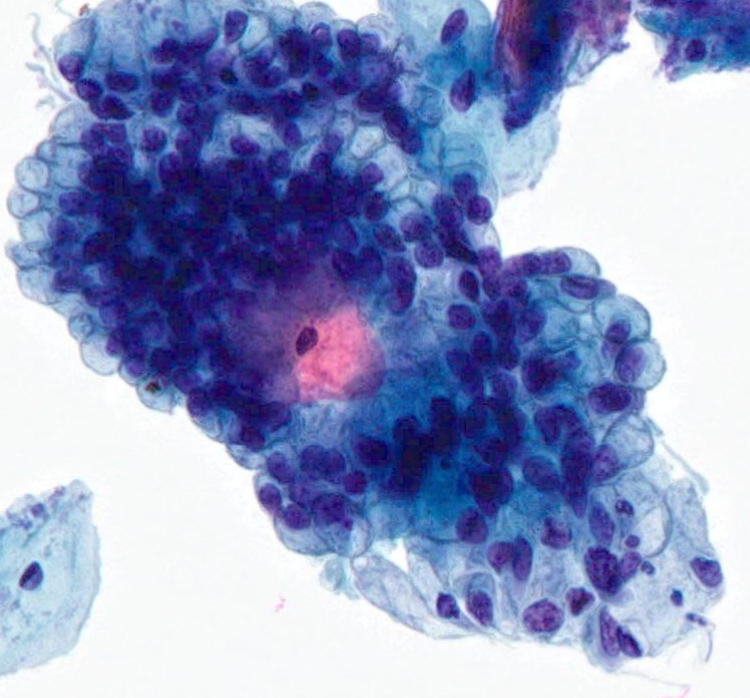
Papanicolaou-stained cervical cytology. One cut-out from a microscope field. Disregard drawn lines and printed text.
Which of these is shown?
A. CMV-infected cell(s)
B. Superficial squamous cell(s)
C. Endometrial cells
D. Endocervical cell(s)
D. Endocervical cell(s)